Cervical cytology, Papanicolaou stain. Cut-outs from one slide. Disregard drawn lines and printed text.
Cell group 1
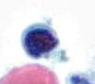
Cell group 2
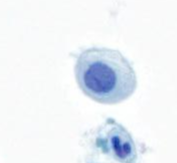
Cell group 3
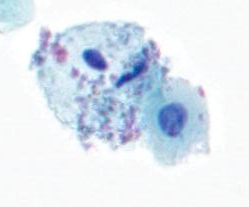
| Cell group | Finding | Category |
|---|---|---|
| 1 | high-grade squamous intraepithelial lesion (HSIL) | epithelial cell abnormality, squamous |
| 2 | basal cell(s) | normal cellular component |
| 3 | intermediate squamous cell(s) | normal cellular component |